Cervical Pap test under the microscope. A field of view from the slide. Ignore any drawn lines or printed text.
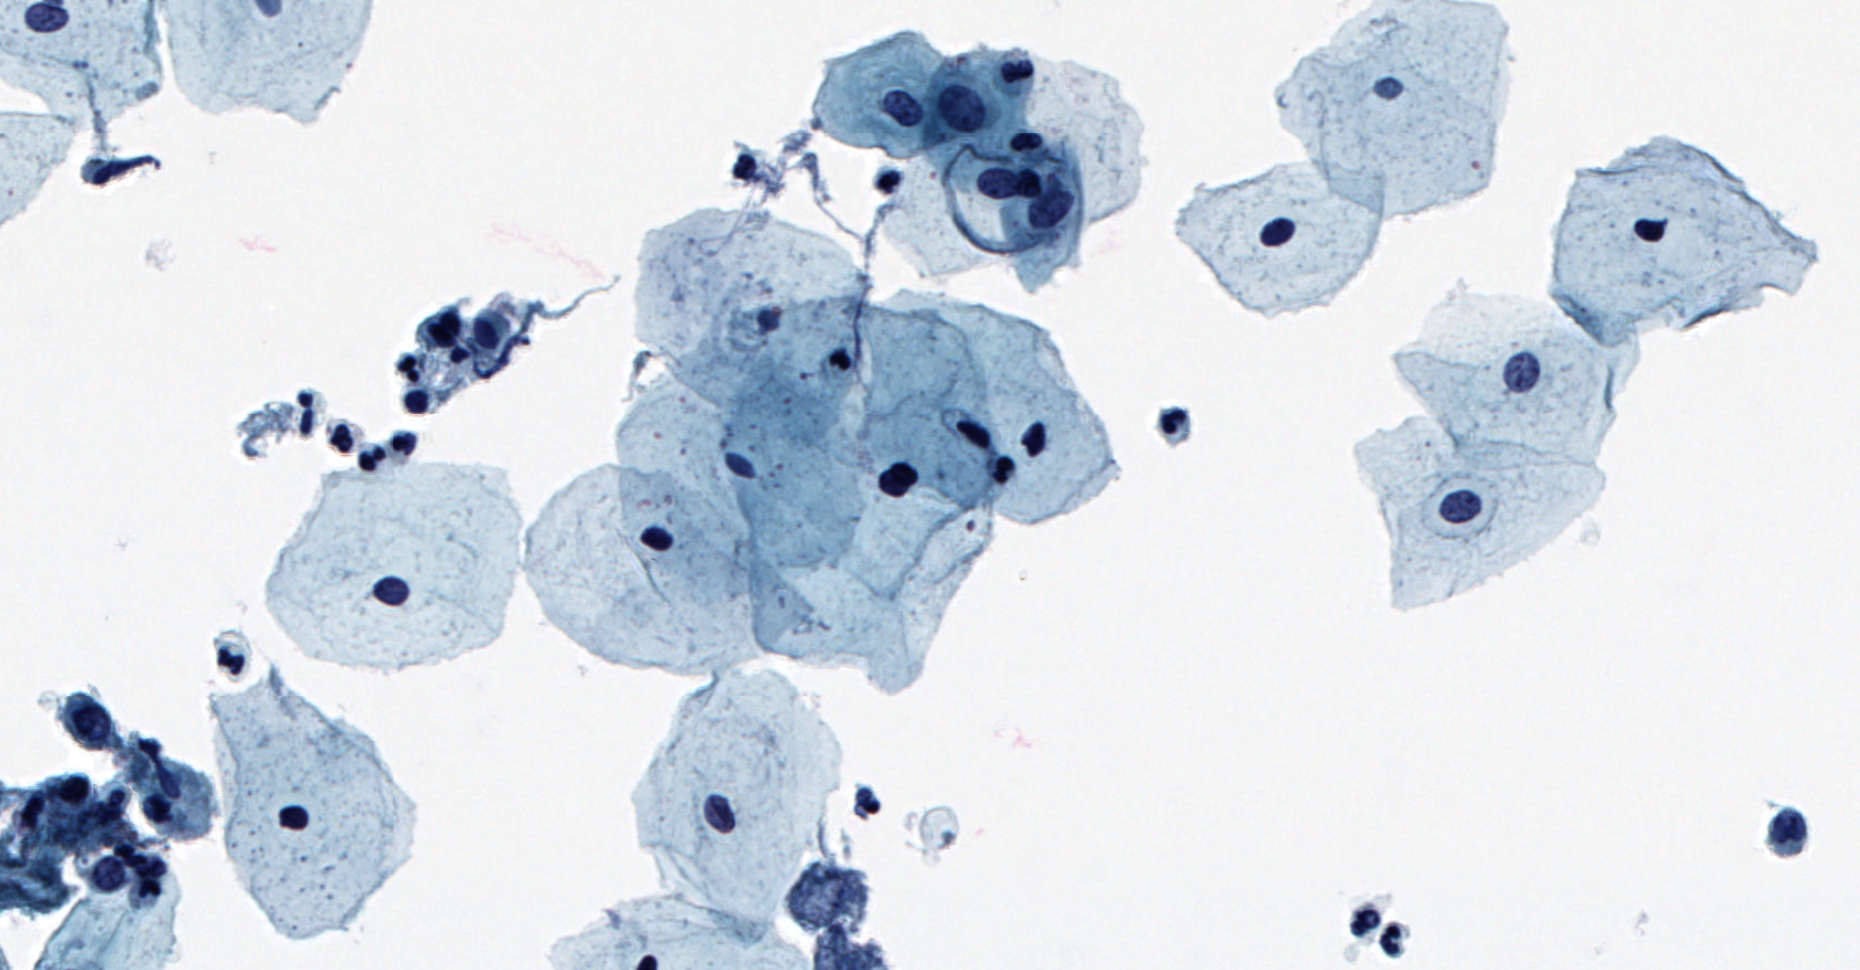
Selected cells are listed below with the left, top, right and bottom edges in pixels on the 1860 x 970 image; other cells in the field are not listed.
Superficial squamous cell(s) at left=144, top=664, right=511, bottom=955
Superficial squamous cell(s) at left=527, top=248, right=1156, bottom=707
Superficial squamous cell(s) at left=1187, top=12, right=1849, bottom=276
Neutrophil(s) at left=1248, top=810, right=1482, bottom=965
Intermediate squamous cell(s) at left=1329, top=294, right=1729, bottom=722